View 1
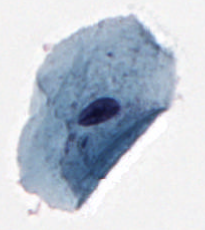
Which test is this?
Cervical cytology, Papanicolaou stain.
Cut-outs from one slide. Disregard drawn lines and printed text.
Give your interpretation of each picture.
Seen here: intermediate squamous cell(s) (category: normal cellular component).
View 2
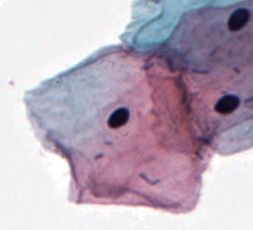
Interpretation: superficial squamous cell(s).
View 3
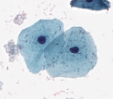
This shows intermediate squamous cell(s).